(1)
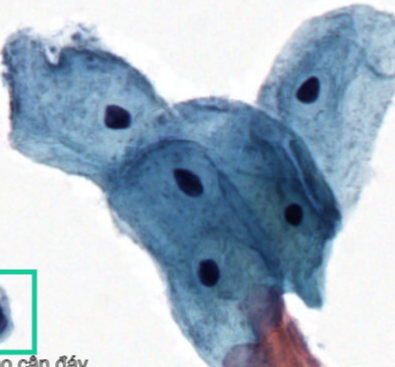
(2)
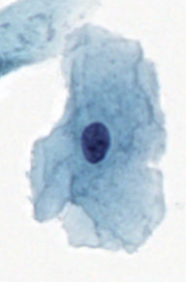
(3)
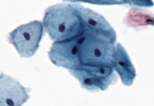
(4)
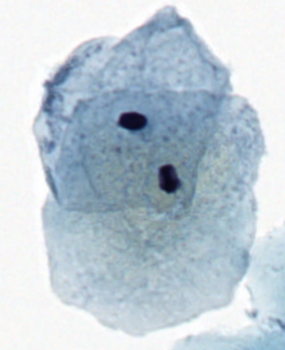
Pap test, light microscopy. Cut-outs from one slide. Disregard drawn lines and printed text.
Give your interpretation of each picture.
Image 1: superficial squamous cell(s)
Image 2: intermediate squamous cell(s)
Image 3: intermediate squamous cell(s)
Image 4: superficial squamous cell(s)